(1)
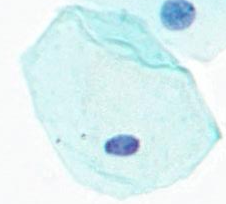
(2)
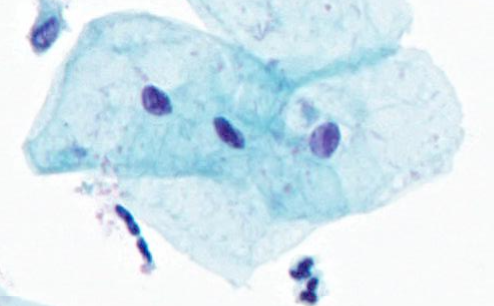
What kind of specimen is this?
Pap test, light microscopy.
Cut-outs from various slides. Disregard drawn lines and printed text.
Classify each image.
Image 1: intermediate squamous cell(s)
Image 2: intermediate squamous cell(s)